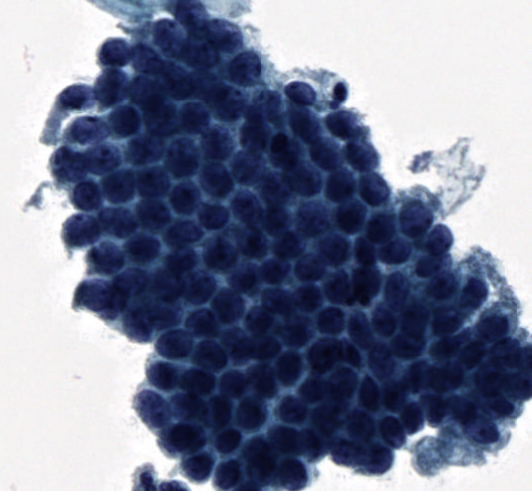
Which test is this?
Cervical cytology, Papanicolaou stain.
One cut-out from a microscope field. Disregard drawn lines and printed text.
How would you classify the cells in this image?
The finding here is endocervical glandular cell(s).